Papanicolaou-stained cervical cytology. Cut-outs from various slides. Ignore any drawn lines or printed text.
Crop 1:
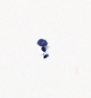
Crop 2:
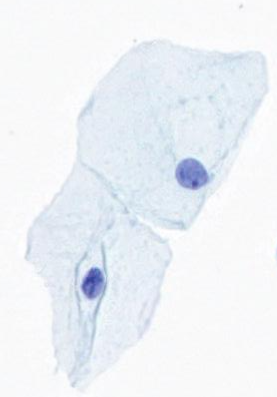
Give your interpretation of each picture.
Crop 1: neutrophil(s)
Crop 2: intermediate squamous cell(s)